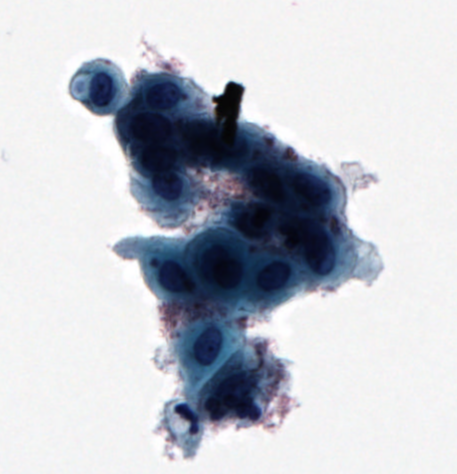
Pap test, light microscopy.
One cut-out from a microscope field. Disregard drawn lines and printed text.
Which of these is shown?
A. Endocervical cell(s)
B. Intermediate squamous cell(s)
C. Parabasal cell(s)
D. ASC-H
C. Parabasal cell(s)